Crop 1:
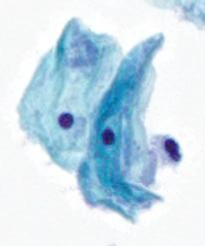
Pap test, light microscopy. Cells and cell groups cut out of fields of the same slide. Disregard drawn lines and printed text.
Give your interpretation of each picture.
This shows superficial squamous cell(s).
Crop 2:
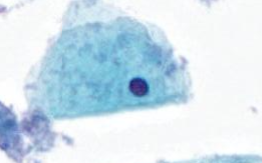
Seen here: superficial squamous cell(s) (category: normal cellular component).
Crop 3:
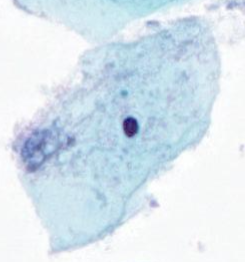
The finding here is superficial squamous cell(s).
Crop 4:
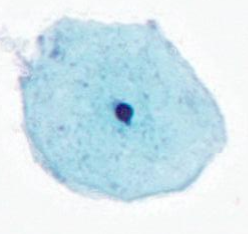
Superficial squamous cell(s).
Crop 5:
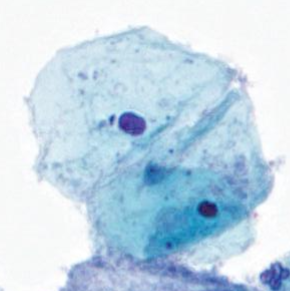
Seen here: intermediate squamous cell(s) (category: normal cellular component).